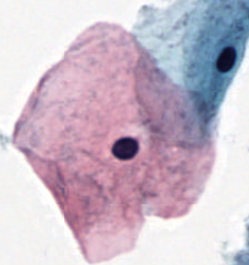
Gynecologic cytology (Pap test).
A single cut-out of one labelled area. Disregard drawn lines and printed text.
Interpretation: Gardnerella vaginalis.